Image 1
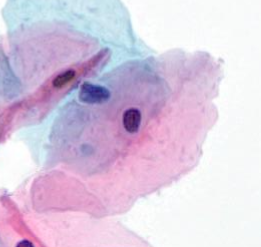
Cervical cytology, Papanicolaou stain.
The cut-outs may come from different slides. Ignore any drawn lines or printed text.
This shows superficial squamous cell(s).
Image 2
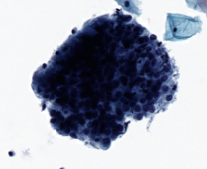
High-grade squamous intraepithelial lesion (HSIL). Category: epithelial cell abnormality, squamous.
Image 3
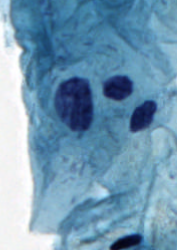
Read as intermediate squamous cell(s).